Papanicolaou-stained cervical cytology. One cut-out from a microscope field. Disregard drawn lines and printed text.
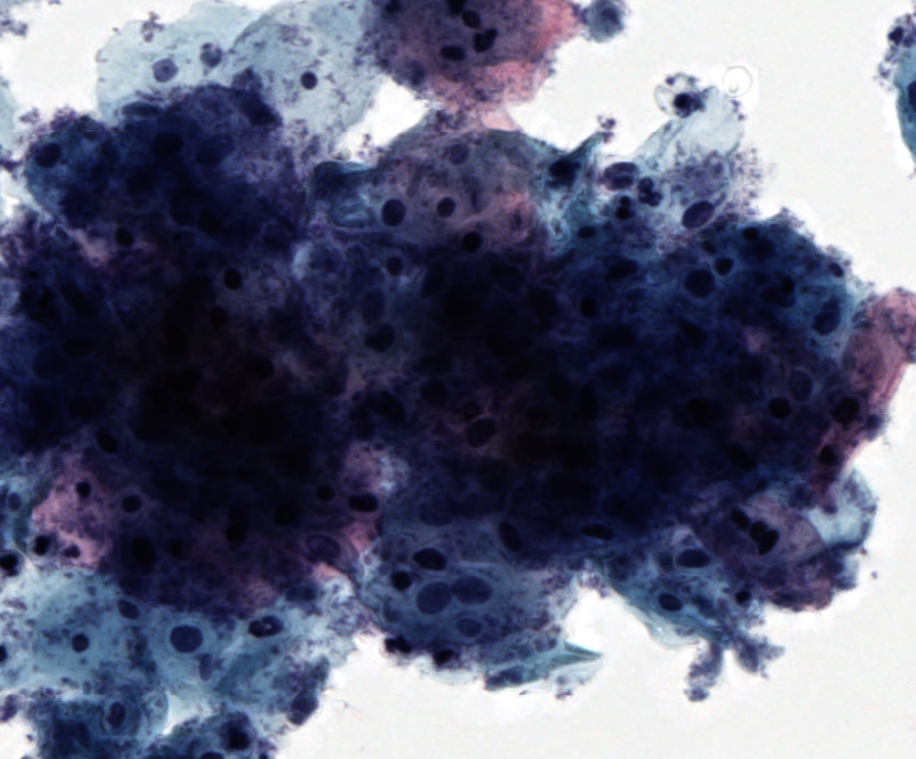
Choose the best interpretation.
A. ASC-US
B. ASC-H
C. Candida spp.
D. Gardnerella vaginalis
D. Gardnerella vaginalis